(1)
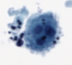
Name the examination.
Cervical Pap test under the microscope.
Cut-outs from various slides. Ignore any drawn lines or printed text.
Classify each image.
Seen here: squamous metaplasia (category: non-neoplastic finding).
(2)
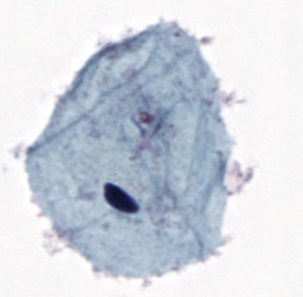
Superficial squamous cell(s).
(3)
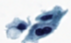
ASC-H.